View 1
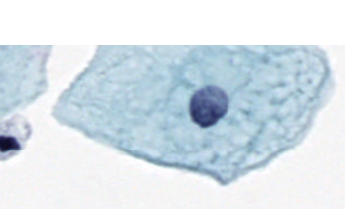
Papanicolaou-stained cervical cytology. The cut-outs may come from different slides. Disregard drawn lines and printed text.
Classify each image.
Intermediate squamous cell(s). Category: normal cellular component.
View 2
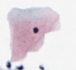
Interpretation: superficial squamous cell(s).
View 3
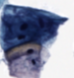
Gardnerella vaginalis (shift in flora suggestive of bacterial vaginosis).
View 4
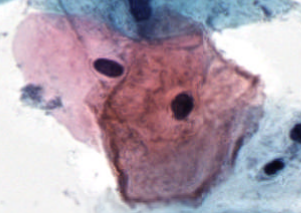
Superficial squamous cell(s). Category: normal cellular component.
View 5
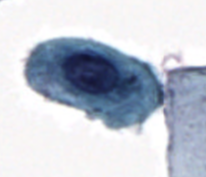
Read as squamous metaplasia.
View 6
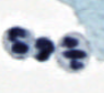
The finding here is polymorphonuclear neutrophil(s).
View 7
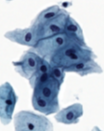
Intermediate squamous cell(s). Category: normal cellular component.
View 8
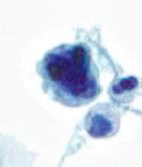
Read as atypical squamous cells, cannot exclude HSIL (ASC-H).